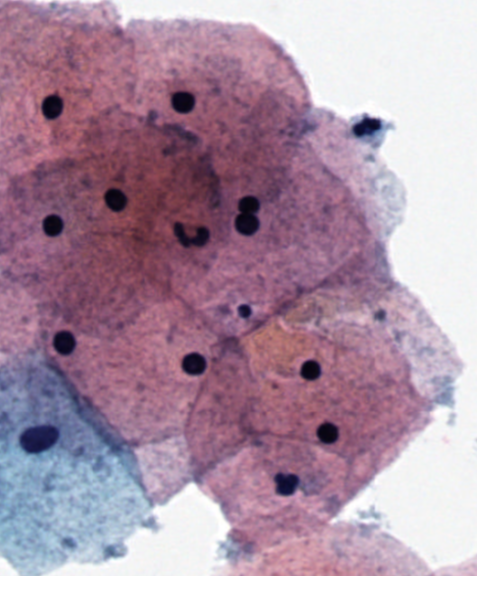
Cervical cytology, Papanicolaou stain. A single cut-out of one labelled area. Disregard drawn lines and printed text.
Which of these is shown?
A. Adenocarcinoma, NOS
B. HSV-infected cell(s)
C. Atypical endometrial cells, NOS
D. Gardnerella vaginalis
D. Gardnerella vaginalis